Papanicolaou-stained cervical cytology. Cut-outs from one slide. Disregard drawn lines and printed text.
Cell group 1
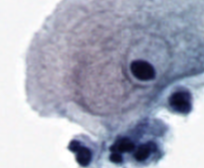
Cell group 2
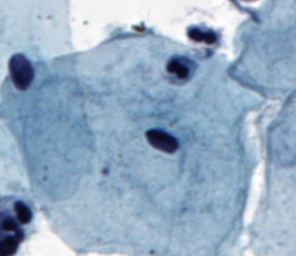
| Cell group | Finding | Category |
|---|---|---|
| 1 | superficial squamous cell(s) | normal cellular component |
| 2 | superficial squamous cell(s) | normal cellular component |